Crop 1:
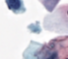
Cervical Pap test under the microscope.
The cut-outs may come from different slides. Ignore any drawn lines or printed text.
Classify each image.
Read as Trichomonas vaginalis.
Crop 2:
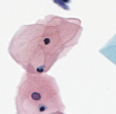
Seen here: superficial squamous cell(s) (category: normal cellular component).
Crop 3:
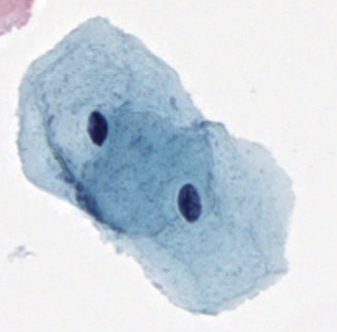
The finding here is intermediate squamous cell(s).
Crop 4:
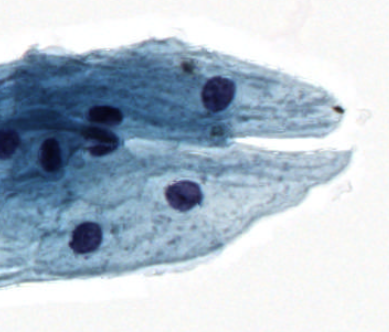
Intermediate squamous cell(s).